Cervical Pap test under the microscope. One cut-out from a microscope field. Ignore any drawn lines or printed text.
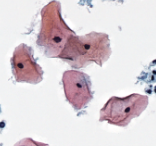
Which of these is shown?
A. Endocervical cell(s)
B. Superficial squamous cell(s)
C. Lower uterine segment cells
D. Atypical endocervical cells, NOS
B. Superficial squamous cell(s)